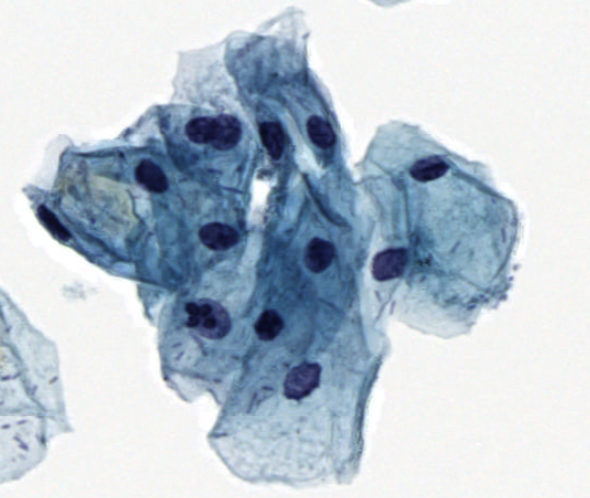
Pap test, light microscopy.
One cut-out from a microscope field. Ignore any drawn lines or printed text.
{"finding": "intermediate squamous cell(s)", "category": "normal cellular component"}